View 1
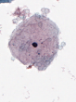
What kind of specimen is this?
Cervical cytology, Papanicolaou stain.
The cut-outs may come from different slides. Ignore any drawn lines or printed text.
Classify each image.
The finding here is superficial squamous cell(s).
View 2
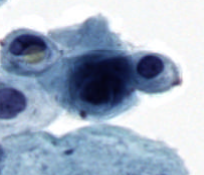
Interpretation: atypical squamous cells, cannot exclude HSIL (ASC-H).
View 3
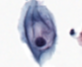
Interpretation: LSIL.
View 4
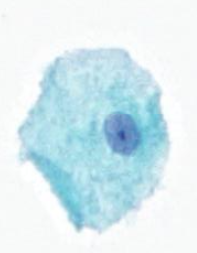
The finding here is intermediate squamous cell(s).
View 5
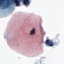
This shows superficial squamous cell(s).